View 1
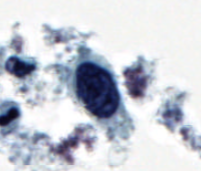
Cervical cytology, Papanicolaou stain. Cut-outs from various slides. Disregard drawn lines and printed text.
Finding: high-grade squamous intraepithelial lesion (HSIL)
Category: epithelial cell abnormality, squamous
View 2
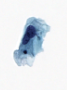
Finding: low-grade squamous intraepithelial lesion (LSIL)
Category: epithelial cell abnormality, squamous
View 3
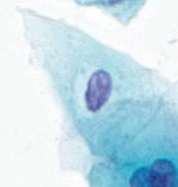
Finding: intermediate squamous cell(s)
Category: normal cellular component
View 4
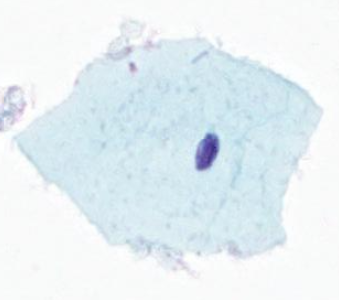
Finding: superficial squamous cell(s)
Category: normal cellular component
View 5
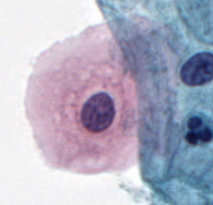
Finding: intermediate squamous cell(s)
Category: normal cellular component
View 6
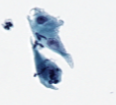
Finding: squamous cell(s) with repair
Category: non-neoplastic finding
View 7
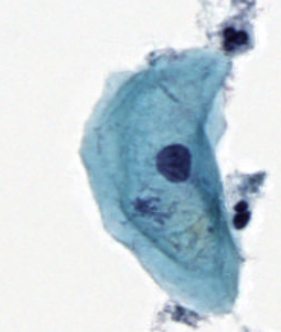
Finding: intermediate squamous cell(s)
Category: normal cellular component
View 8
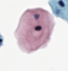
Finding: superficial squamous cell(s)
Category: normal cellular component